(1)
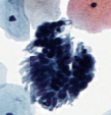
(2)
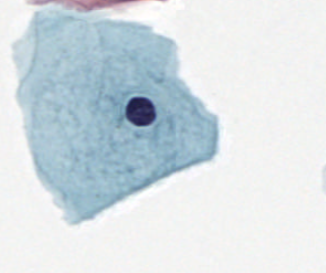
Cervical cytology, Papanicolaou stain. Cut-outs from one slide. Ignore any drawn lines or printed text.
Image 1: endocervical cell(s)
Image 2: intermediate squamous cell(s)